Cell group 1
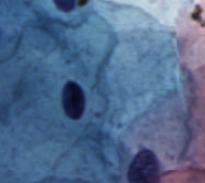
Gynecologic cytology (Pap test).
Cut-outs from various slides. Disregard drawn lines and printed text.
{"finding": "intermediate squamous cell(s)", "category": "normal cellular component"}
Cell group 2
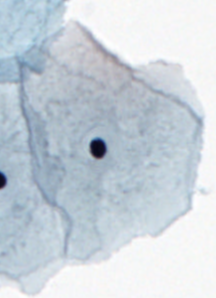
{"finding": "superficial squamous cell(s)", "category": "normal cellular component"}
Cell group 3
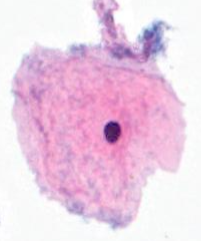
{"finding": "superficial squamous cell(s)", "category": "normal cellular component"}
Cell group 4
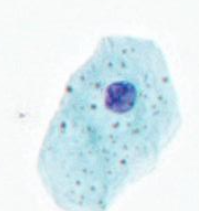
{"finding": "superficial squamous cell(s)", "category": "normal cellular component"}
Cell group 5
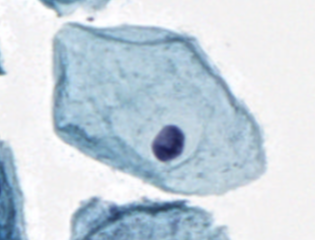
{"finding": "intermediate squamous cell(s)", "category": "normal cellular component"}
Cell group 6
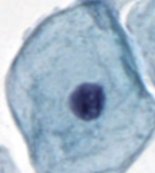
{"finding": "intermediate squamous cell(s)", "category": "normal cellular component"}